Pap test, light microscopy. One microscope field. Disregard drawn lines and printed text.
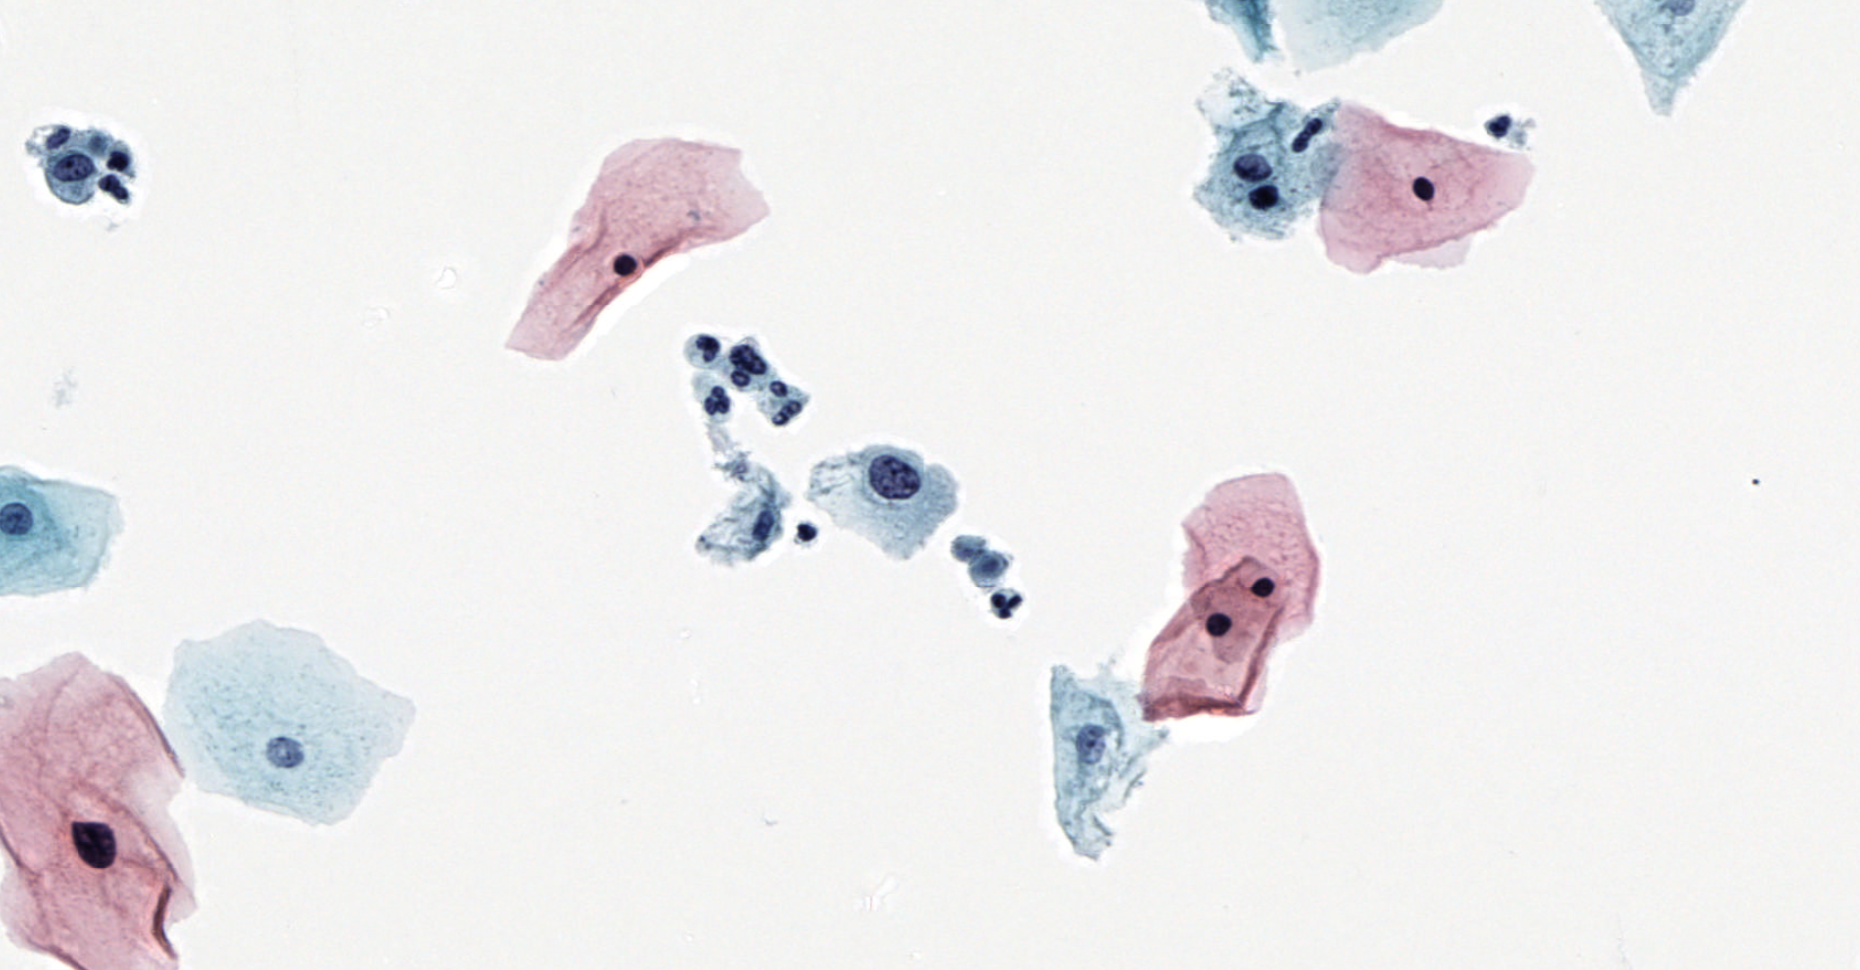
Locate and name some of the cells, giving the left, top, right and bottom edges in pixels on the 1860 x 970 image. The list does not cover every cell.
Squamous cell(s) with repair at left=694, top=314, right=1127, bottom=626